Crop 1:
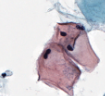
Cervical cytology, Papanicolaou stain.
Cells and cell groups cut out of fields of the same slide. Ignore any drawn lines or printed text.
{"finding": "superficial squamous cell(s)", "category": "normal cellular component"}
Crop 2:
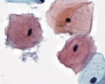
{"finding": "superficial squamous cell(s)", "category": "normal cellular component"}
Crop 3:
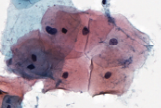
{"finding": "superficial squamous cell(s)", "category": "normal cellular component"}
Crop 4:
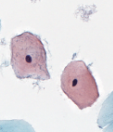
{"finding": "superficial squamous cell(s)", "category": "normal cellular component"}